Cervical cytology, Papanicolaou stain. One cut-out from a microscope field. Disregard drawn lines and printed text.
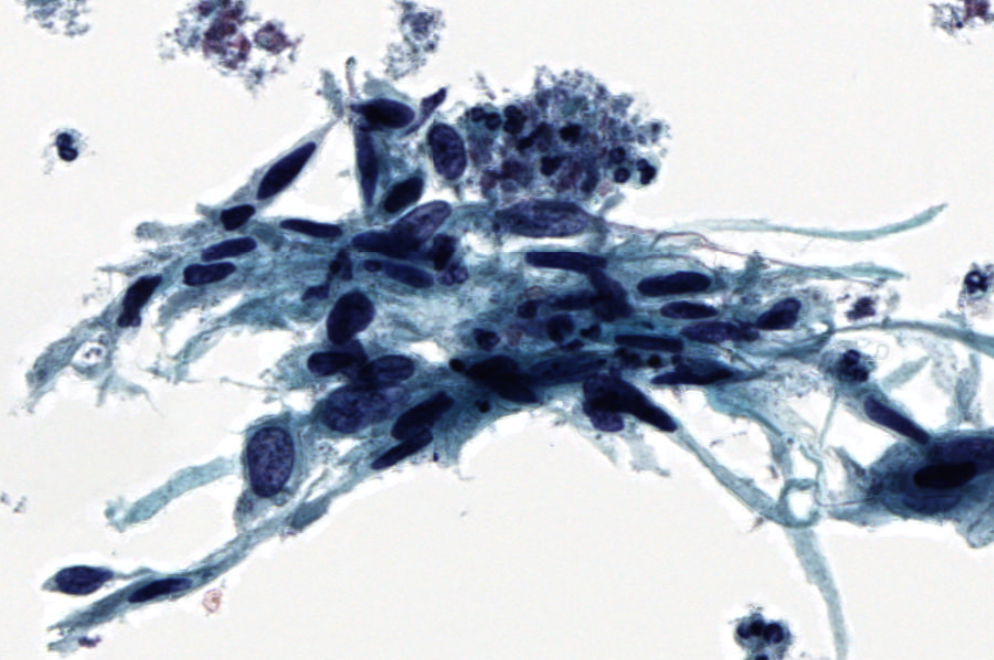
Finding: squamous cell carcinoma
Category: epithelial cell abnormality, squamous